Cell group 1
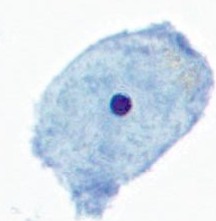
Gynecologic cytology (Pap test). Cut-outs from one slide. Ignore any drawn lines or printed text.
Read as Gardnerella vaginalis.
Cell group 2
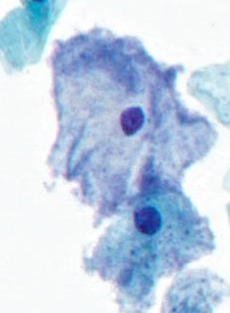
Interpretation: Gardnerella vaginalis.
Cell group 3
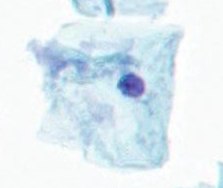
This shows Gardnerella vaginalis.
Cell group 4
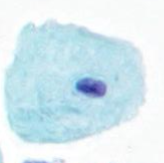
Interpretation: intermediate squamous cell(s).
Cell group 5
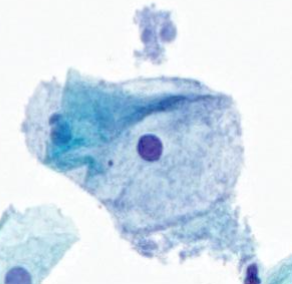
Gardnerella vaginalis.
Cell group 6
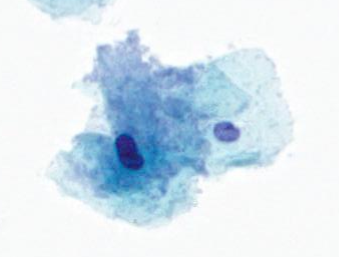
Gardnerella vaginalis. Category: organism.
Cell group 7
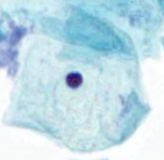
The finding here is superficial squamous cell(s).
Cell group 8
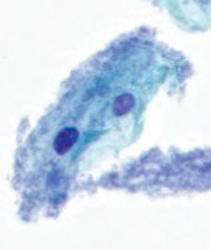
Gardnerella vaginalis. Category: organism.